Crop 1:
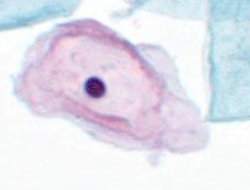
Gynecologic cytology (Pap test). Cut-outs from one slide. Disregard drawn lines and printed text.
Seen here: superficial squamous cell(s) (category: normal cellular component).
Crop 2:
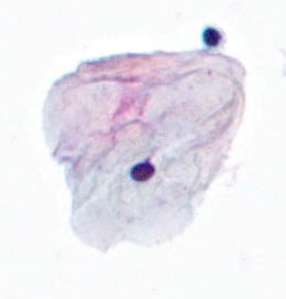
Read as superficial squamous cell(s).
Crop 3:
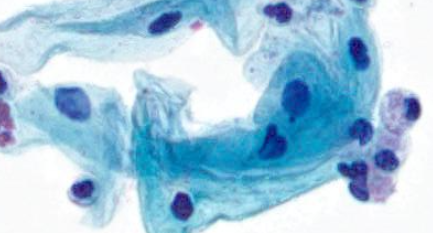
Read as ASC-US.
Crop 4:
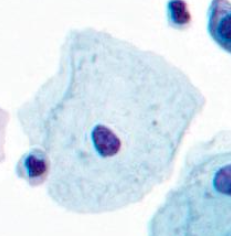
Interpretation: intermediate squamous cell(s).
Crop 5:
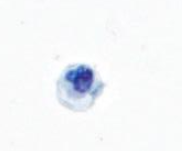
The finding here is polymorphonuclear neutrophil(s).